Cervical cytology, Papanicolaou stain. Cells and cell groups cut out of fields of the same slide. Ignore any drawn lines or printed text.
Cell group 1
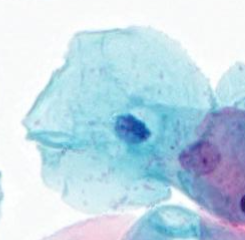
Interpretation: intermediate squamous cell(s).
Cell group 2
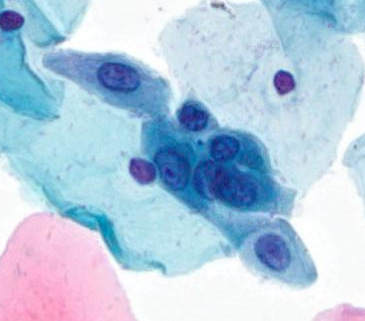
The finding here is squamous metaplasia.
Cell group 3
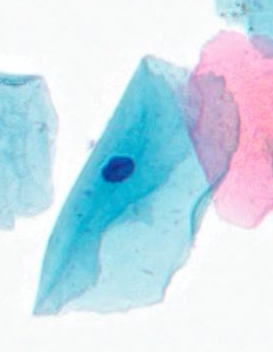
Seen here: superficial squamous cell(s) (category: normal cellular component).